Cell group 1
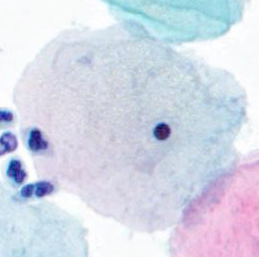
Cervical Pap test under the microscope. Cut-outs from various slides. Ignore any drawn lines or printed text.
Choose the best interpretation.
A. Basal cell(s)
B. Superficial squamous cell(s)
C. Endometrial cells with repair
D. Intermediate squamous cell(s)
B. Superficial squamous cell(s)
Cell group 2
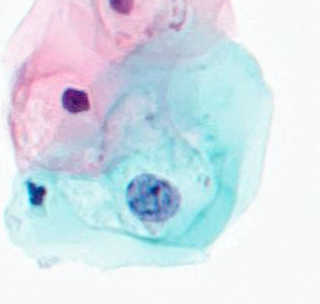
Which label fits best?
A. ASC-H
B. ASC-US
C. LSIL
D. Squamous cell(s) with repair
C. LSIL